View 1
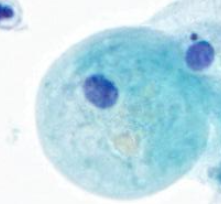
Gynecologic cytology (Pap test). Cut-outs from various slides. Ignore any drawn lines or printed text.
{"finding": "intermediate squamous cell(s)", "category": "normal cellular component"}
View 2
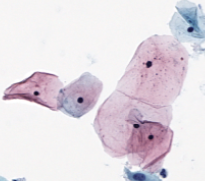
{"finding": "superficial squamous cell(s)", "category": "normal cellular component"}